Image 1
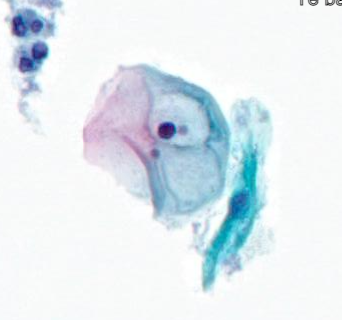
Gynecologic cytology (Pap test).
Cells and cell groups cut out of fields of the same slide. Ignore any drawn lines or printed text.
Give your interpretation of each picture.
Superficial squamous cell(s). Category: normal cellular component.
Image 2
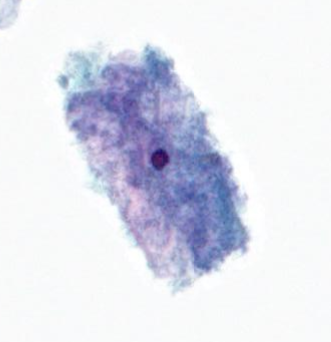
Interpretation: shift in flora suggestive of bacterial vaginosis.
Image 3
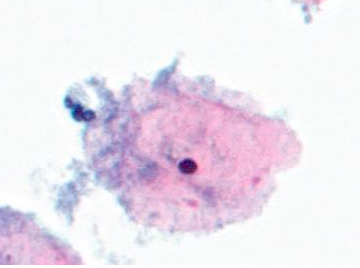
Superficial squamous cell(s).
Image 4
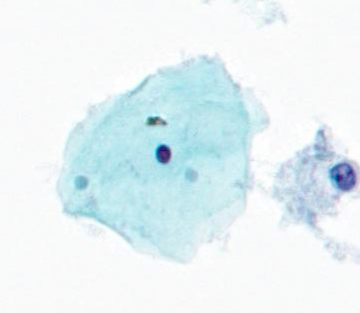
Superficial squamous cell(s).
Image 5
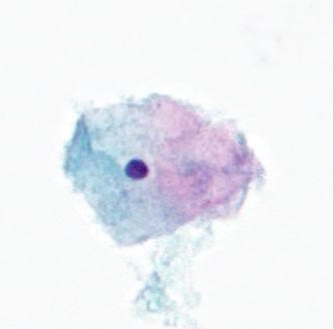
Seen here: superficial squamous cell(s) (category: normal cellular component).